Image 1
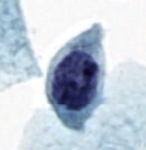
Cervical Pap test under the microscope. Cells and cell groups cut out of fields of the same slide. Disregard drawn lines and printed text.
Atypical squamous cells, cannot exclude HSIL (ASC-H).
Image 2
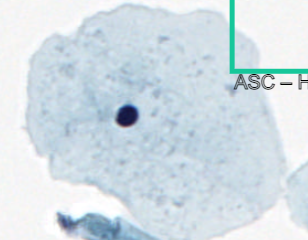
Superficial squamous cell(s). Category: normal cellular component.
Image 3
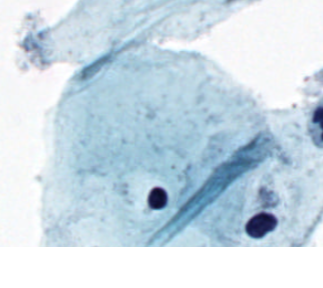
Seen here: superficial squamous cell(s) (category: normal cellular component).
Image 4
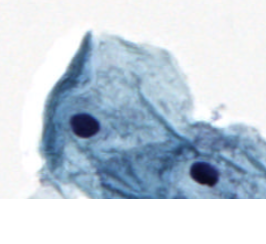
The finding here is intermediate squamous cell(s).
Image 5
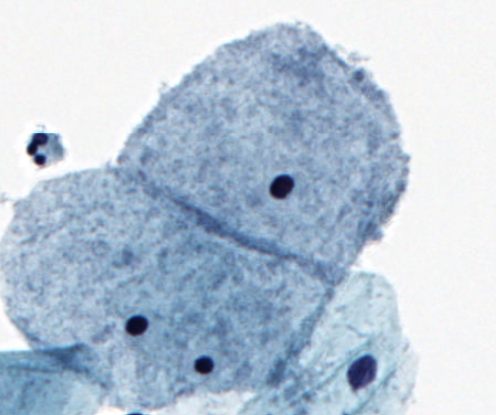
Gardnerella vaginalis.